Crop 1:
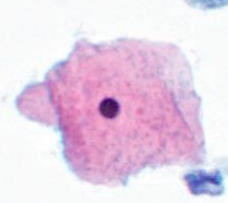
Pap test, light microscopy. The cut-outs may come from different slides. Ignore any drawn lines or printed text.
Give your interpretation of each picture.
Seen here: superficial squamous cell(s) (category: normal cellular component).
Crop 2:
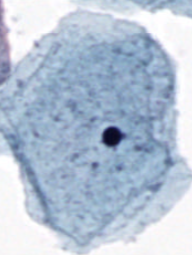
This shows superficial squamous cell(s).
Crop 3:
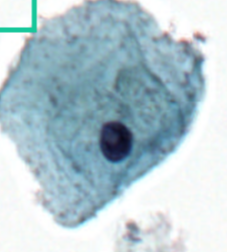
Intermediate squamous cell(s).
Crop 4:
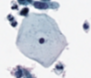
This shows superficial squamous cell(s).